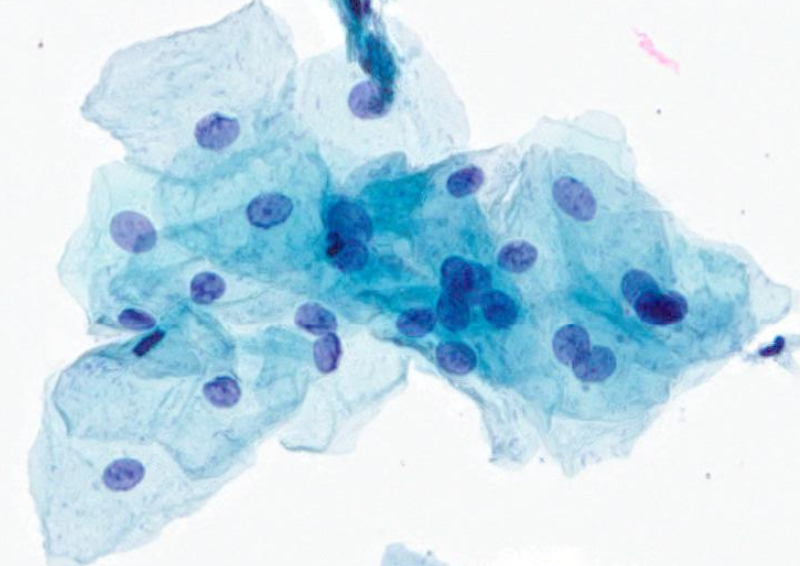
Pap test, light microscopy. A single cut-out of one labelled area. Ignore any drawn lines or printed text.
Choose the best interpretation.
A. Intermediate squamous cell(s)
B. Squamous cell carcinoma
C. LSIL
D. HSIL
A. Intermediate squamous cell(s)